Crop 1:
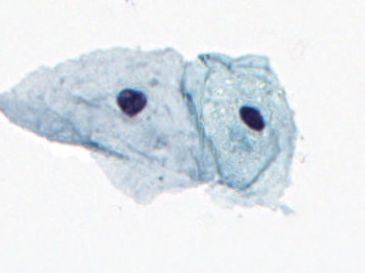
Pap test, light microscopy.
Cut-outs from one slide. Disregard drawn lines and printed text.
Seen here: intermediate squamous cell(s) (category: normal cellular component).
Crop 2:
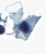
Read as parabasal cell(s).
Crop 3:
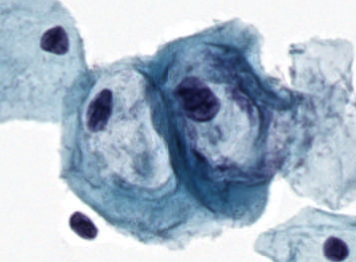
Seen here: low-grade squamous intraepithelial lesion (LSIL) (category: epithelial cell abnormality, squamous).